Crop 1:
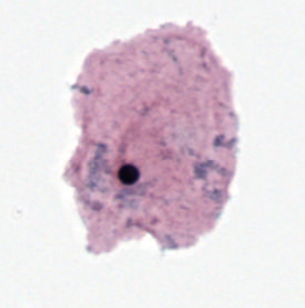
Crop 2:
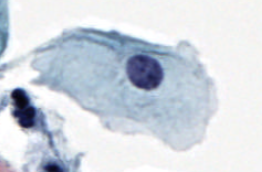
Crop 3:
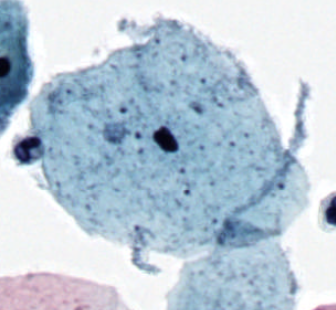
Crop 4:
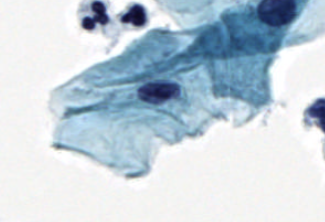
Cervical cytology, Papanicolaou stain.
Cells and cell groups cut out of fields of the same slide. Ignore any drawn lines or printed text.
Crop 1: superficial squamous cell(s)
Crop 2: intermediate squamous cell(s)
Crop 3: superficial squamous cell(s)
Crop 4: intermediate squamous cell(s)